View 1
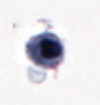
Papanicolaou-stained cervical cytology.
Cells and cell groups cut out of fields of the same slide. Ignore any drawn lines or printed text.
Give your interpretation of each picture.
Interpretation: histiocyte(s).
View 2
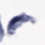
Seen here: endocervical glandular cell(s) (category: normal cellular component).
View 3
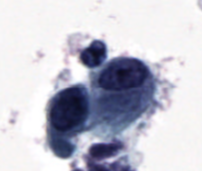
This shows squamous metaplasia.
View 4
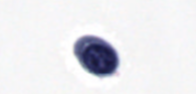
Read as lymphocyte(s).
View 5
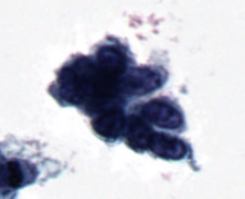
The finding here is cell(s) infected with herpes simplex virus (HSV).
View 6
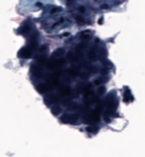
Endocervical glandular cell(s).
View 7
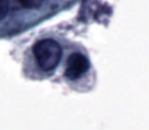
Interpretation: histiocyte(s).
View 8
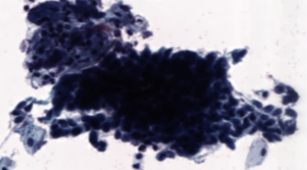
Endocervical glandular cell(s).